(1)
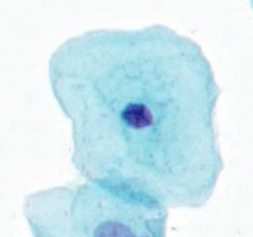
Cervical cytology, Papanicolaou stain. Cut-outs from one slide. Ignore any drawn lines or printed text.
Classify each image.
Interpretation: intermediate squamous cell(s).
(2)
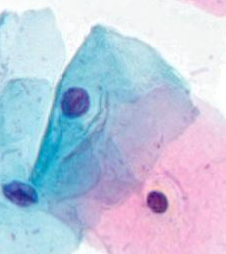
Seen here: superficial squamous cell(s) (category: normal cellular component).
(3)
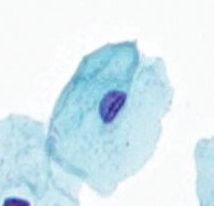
The finding here is intermediate squamous cell(s).
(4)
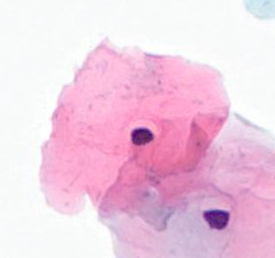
Seen here: superficial squamous cell(s) (category: normal cellular component).
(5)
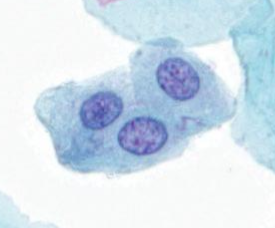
Squamous metaplasia.
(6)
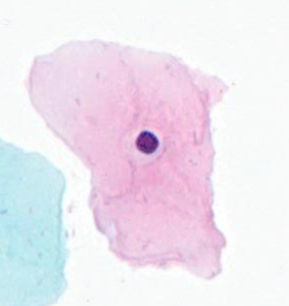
The finding here is superficial squamous cell(s).